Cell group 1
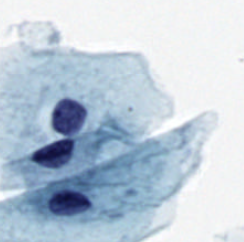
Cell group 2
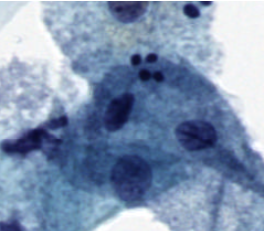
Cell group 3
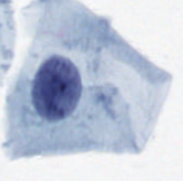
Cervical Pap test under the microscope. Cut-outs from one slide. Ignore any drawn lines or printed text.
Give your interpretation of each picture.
Cell group 1: intermediate squamous cell(s)
Cell group 2: intermediate squamous cell(s)
Cell group 3: intermediate squamous cell(s)